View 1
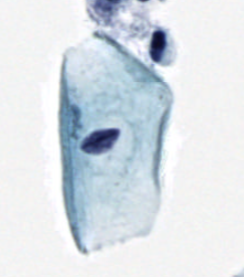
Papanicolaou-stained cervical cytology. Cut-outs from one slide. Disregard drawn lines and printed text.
Finding: intermediate squamous cell(s)
Category: normal cellular component
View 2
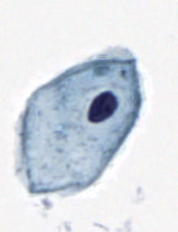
Finding: intermediate squamous cell(s)
Category: normal cellular component
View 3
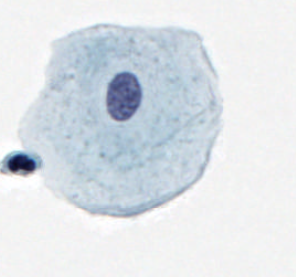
Finding: intermediate squamous cell(s)
Category: normal cellular component
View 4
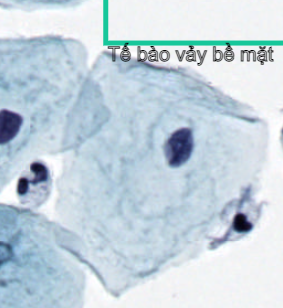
Finding: intermediate squamous cell(s)
Category: normal cellular component
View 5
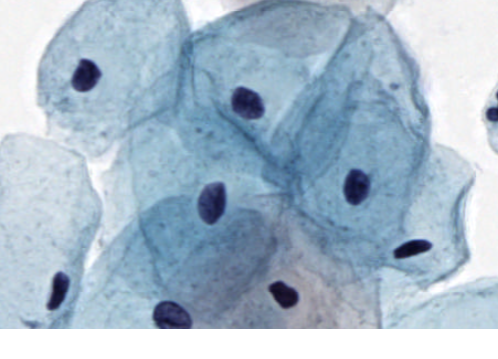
Finding: intermediate squamous cell(s)
Category: normal cellular component
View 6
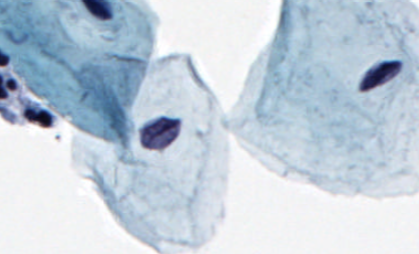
Finding: intermediate squamous cell(s)
Category: normal cellular component
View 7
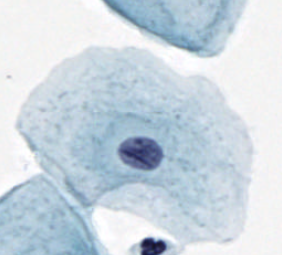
Finding: intermediate squamous cell(s)
Category: normal cellular component
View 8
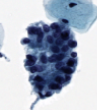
Finding: endocervical glandular cell(s)
Category: normal cellular component